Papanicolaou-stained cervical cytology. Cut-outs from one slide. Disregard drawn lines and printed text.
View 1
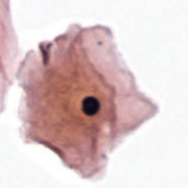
{"finding": "superficial squamous cell(s)", "category": "normal cellular component"}
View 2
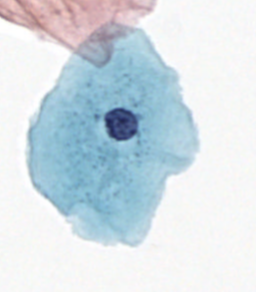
{"finding": "intermediate squamous cell(s)", "category": "normal cellular component"}
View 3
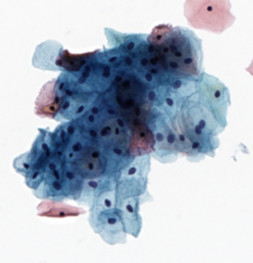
{"finding": "ASC-US", "category": "epithelial cell abnormality, squamous"}
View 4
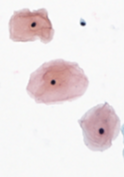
{"finding": "superficial squamous cell(s)", "category": "normal cellular component"}